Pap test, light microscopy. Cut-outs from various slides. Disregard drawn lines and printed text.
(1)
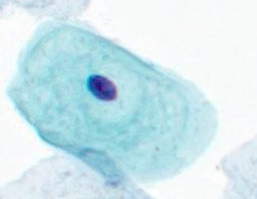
Finding: intermediate squamous cell(s)
Category: normal cellular component
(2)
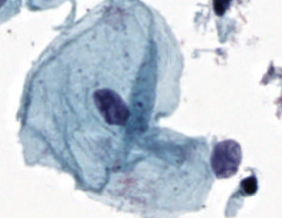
Finding: intermediate squamous cell(s)
Category: normal cellular component
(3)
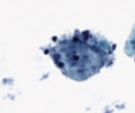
Finding: Gardnerella vaginalis (shift in flora suggestive of bacterial vaginosis)
Category: organism
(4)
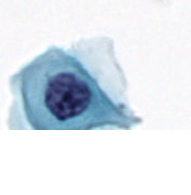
Finding: atypical squamous cells of undetermined significance (ASC-US)
Category: epithelial cell abnormality, squamous
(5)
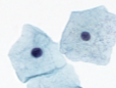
Finding: intermediate squamous cell(s)
Category: normal cellular component